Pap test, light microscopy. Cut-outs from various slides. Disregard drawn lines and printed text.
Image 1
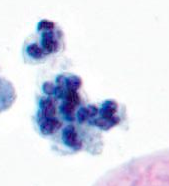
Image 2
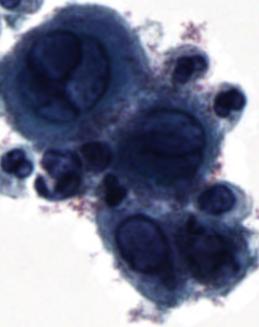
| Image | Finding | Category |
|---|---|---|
| 1 | neutrophil(s) | - |
| 2 | HSV-infected cell(s) | organism |